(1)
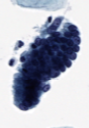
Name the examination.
Pap test, light microscopy.
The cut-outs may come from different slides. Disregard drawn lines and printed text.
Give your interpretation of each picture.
The finding here is endocervical glandular cell(s).
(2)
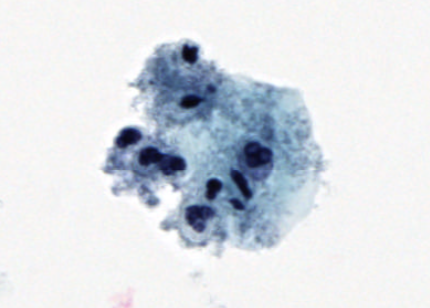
Interpretation: Gardnerella vaginalis (shift in flora suggestive of bacterial vaginosis).
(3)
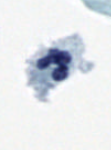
Interpretation: polymorphonuclear neutrophil(s).
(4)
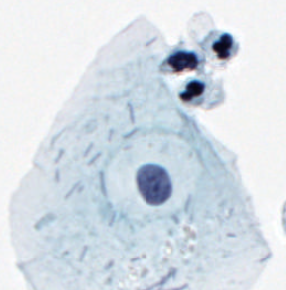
This shows intermediate squamous cell(s).
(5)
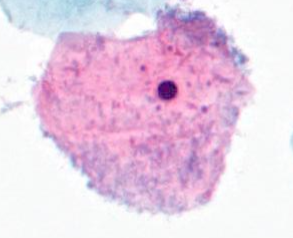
Read as Gardnerella vaginalis (shift in flora suggestive of bacterial vaginosis).